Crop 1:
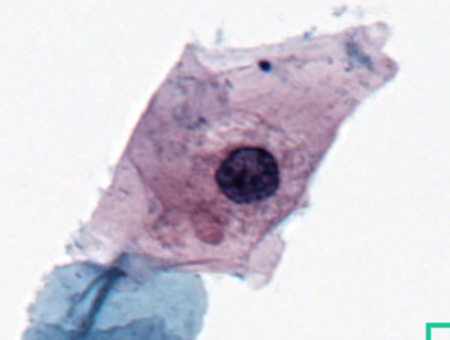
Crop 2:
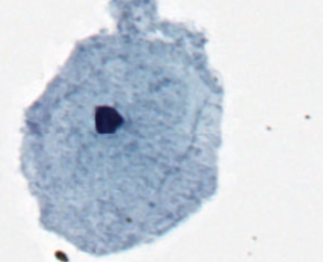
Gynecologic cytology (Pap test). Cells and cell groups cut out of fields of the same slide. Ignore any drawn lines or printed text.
{"crop_1": "ASC-US", "crop_2": "superficial squamous cell(s)"}